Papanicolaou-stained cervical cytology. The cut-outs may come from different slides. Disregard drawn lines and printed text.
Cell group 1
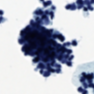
This shows neutrophil(s).
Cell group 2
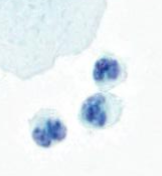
Interpretation: neutrophil(s).
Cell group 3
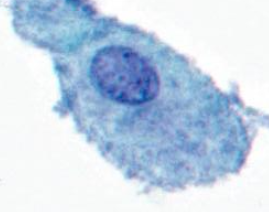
The finding here is LSIL.
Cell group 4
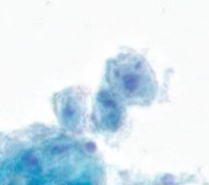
Seen here: Trichomonas vaginalis (category: organism).